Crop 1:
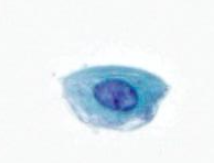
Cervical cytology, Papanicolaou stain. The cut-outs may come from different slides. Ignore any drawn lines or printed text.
{"finding": "squamous metaplasia", "category": "non-neoplastic finding"}
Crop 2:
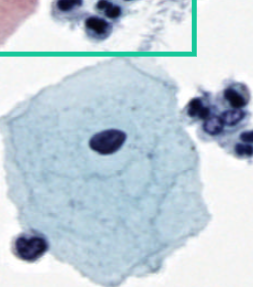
{"finding": "intermediate squamous cell(s)", "category": "normal cellular component"}
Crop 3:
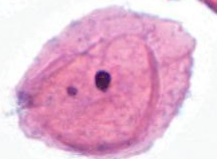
{"finding": "superficial squamous cell(s)", "category": "normal cellular component"}
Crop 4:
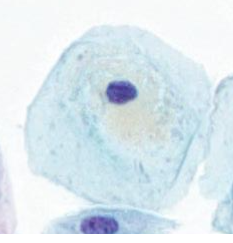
{"finding": "intermediate squamous cell(s)", "category": "normal cellular component"}
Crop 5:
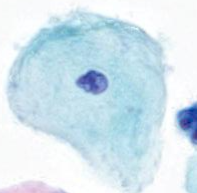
{"finding": "intermediate squamous cell(s)", "category": "normal cellular component"}